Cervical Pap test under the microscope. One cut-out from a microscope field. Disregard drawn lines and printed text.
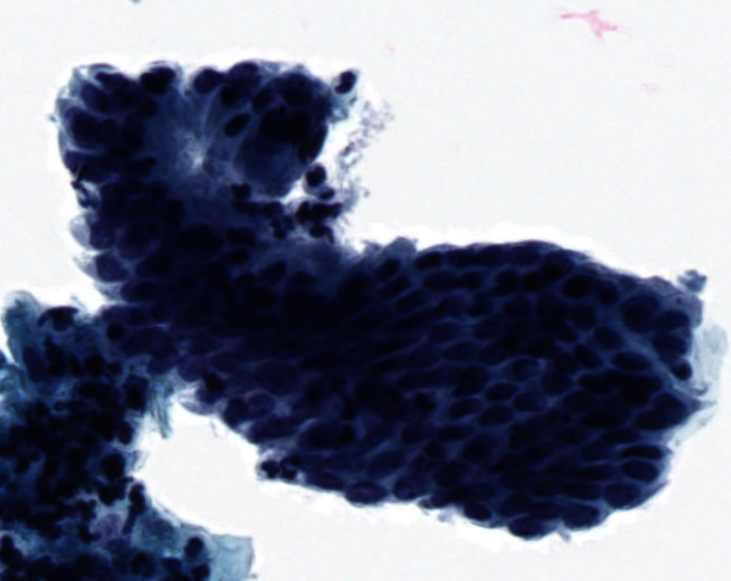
Endocervical cell(s). Category: normal cellular component.